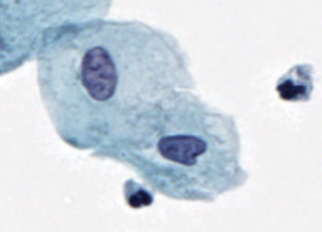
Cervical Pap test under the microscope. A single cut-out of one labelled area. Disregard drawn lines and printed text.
Finding: intermediate squamous cell(s)
Category: normal cellular component